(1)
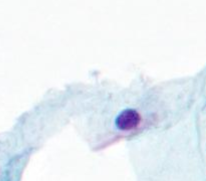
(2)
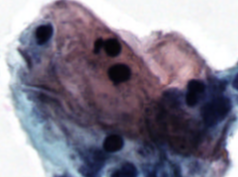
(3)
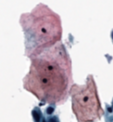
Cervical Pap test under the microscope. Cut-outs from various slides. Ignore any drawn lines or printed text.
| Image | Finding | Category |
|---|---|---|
| 1 | ASC-US | epithelial cell abnormality, squamous |
| 2 | superficial squamous cell(s) | normal cellular component |
| 3 | superficial squamous cell(s) | normal cellular component |